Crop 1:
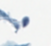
Cervical Pap test under the microscope.
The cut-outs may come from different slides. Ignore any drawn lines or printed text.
The finding here is Trichomonas vaginalis.
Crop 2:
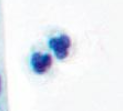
Interpretation: polymorphonuclear neutrophil(s).
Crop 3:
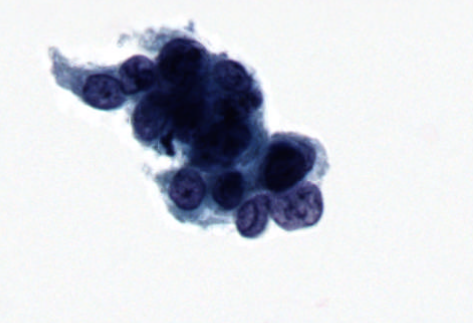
This shows atypical squamous cells, cannot exclude HSIL (ASC-H).
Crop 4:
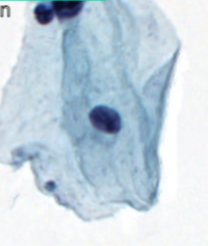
Read as intermediate squamous cell(s).
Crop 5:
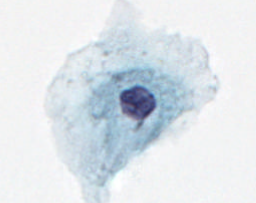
Intermediate squamous cell(s). Category: normal cellular component.
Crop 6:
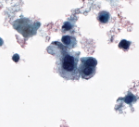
Seen here: high-grade squamous intraepithelial lesion (HSIL) (category: epithelial cell abnormality, squamous).
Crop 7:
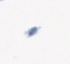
Read as Trichomonas vaginalis.
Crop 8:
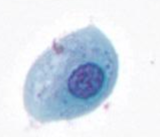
Read as squamous metaplasia.